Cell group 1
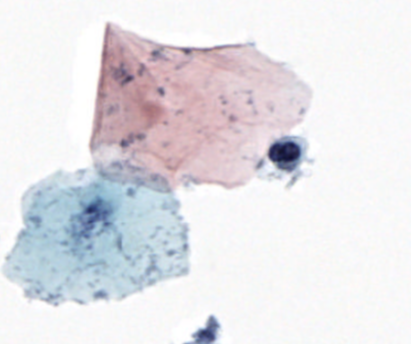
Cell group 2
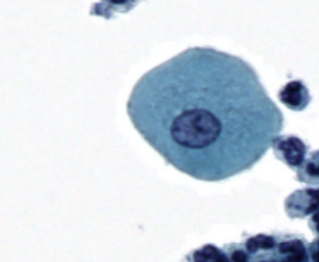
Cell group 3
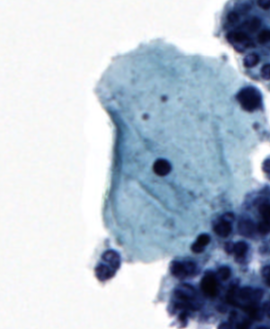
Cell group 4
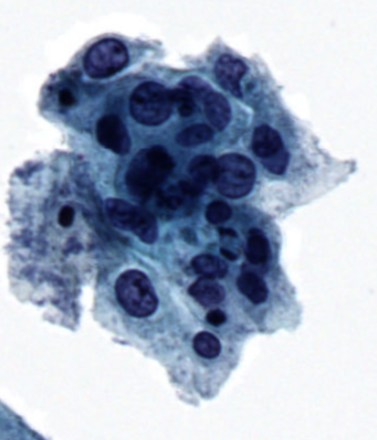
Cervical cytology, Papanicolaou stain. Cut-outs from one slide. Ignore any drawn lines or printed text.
Cell group 1: superficial squamous cell(s)
Cell group 2: squamous metaplasia
Cell group 3: superficial squamous cell(s)
Cell group 4: high-grade squamous intraepithelial lesion (HSIL)